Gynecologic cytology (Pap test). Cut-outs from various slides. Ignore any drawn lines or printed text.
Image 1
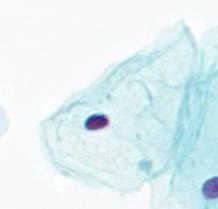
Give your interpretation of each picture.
Superficial squamous cell(s).
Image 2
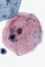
Interpretation: superficial squamous cell(s).
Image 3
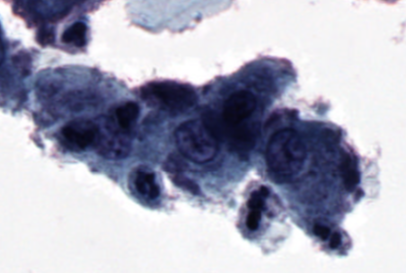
Squamous metaplasia.
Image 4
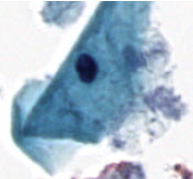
Interpretation: intermediate squamous cell(s).
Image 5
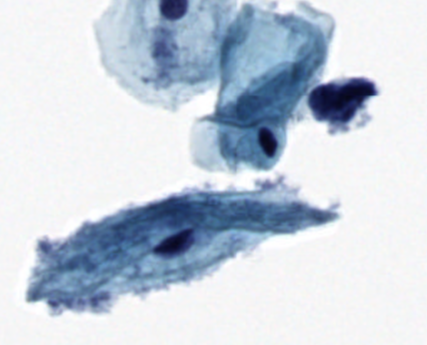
Superficial squamous cell(s). Category: normal cellular component.